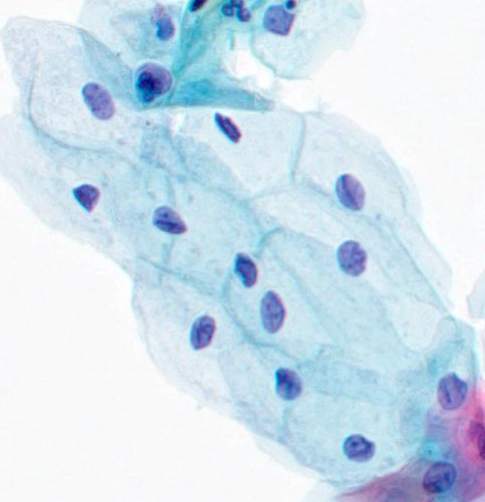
Cervical cytology, Papanicolaou stain.
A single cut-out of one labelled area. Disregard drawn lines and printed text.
{"finding": "intermediate squamous cell(s)", "category": "normal cellular component"}